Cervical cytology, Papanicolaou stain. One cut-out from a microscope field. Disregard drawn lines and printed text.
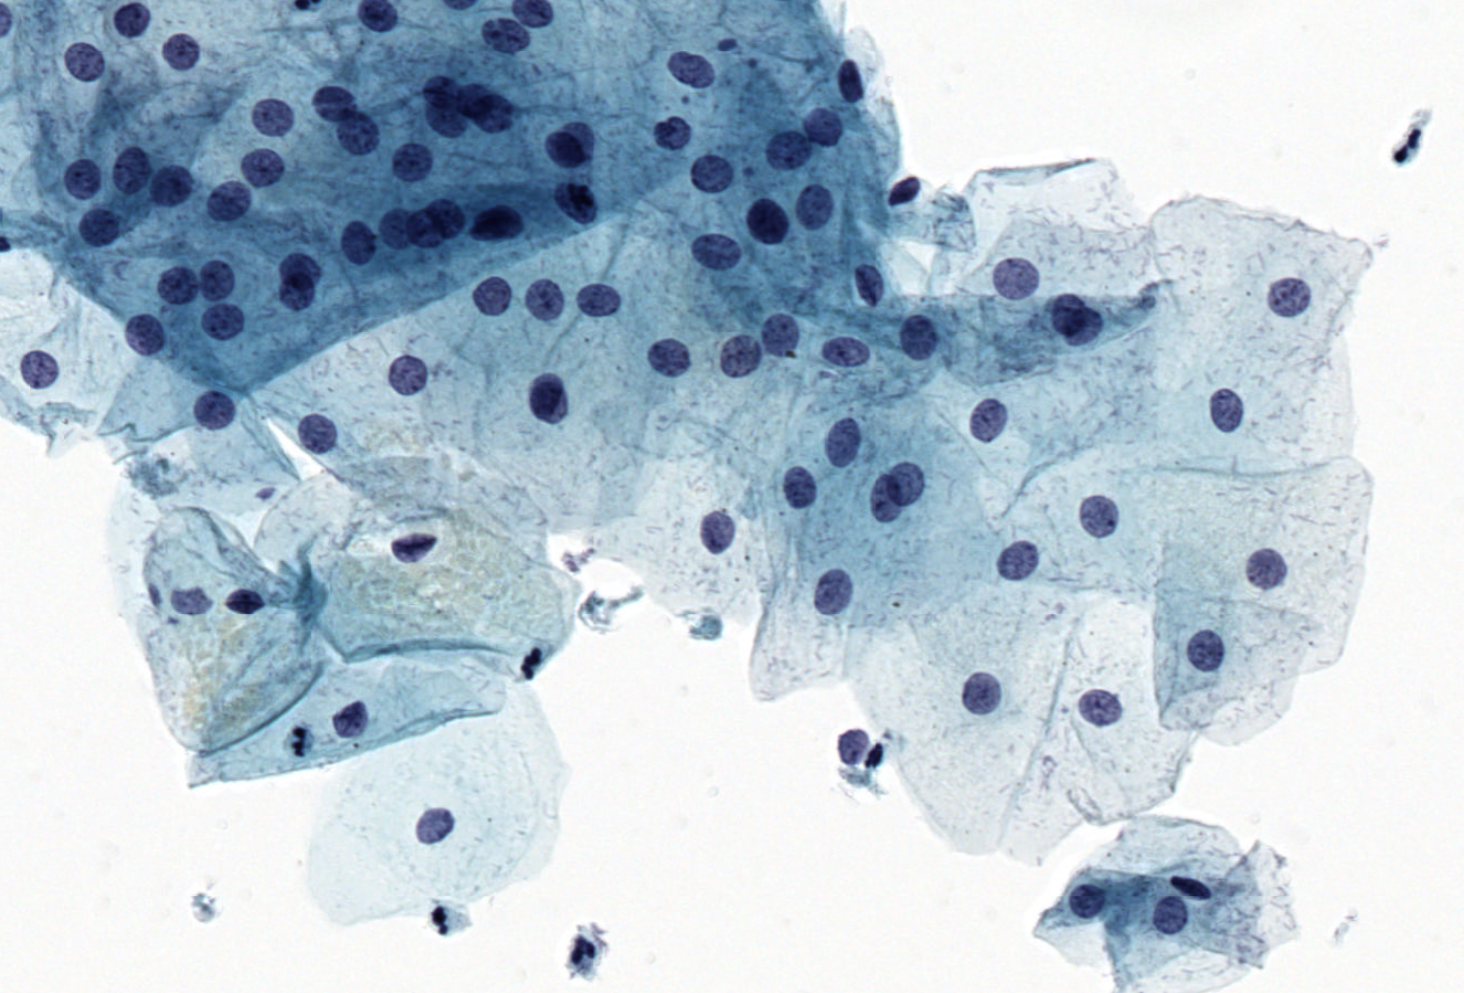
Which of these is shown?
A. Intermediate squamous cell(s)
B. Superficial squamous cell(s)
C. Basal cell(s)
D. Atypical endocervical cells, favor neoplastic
A. Intermediate squamous cell(s)